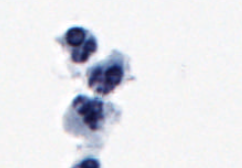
Gynecologic cytology (Pap test).
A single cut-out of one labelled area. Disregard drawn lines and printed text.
Finding: polymorphonuclear neutrophil(s)